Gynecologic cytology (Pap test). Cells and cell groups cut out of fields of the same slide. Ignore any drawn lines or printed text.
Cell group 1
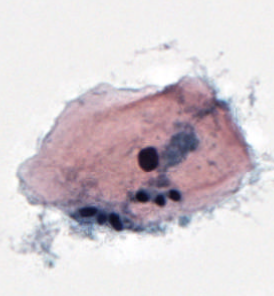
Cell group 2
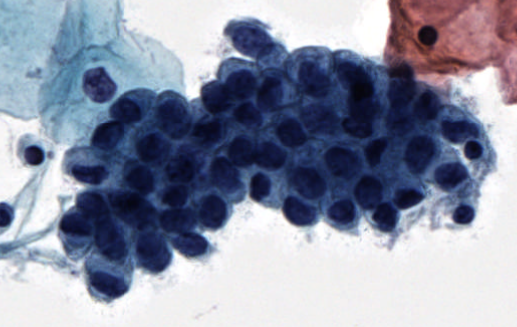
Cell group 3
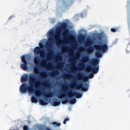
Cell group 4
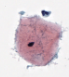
Cell group 1: superficial squamous cell(s)
Cell group 2: endocervical glandular cell(s)
Cell group 3: endocervical glandular cell(s)
Cell group 4: superficial squamous cell(s)